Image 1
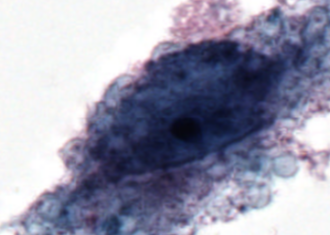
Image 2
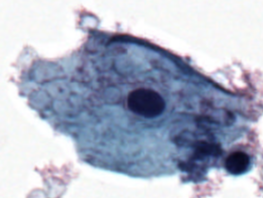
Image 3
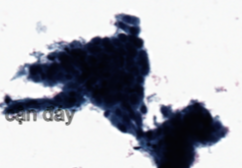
Pap test, light microscopy.
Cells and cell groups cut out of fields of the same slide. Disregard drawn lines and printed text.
Image 1: superficial squamous cell(s)
Image 2: intermediate squamous cell(s)
Image 3: endometrial cells